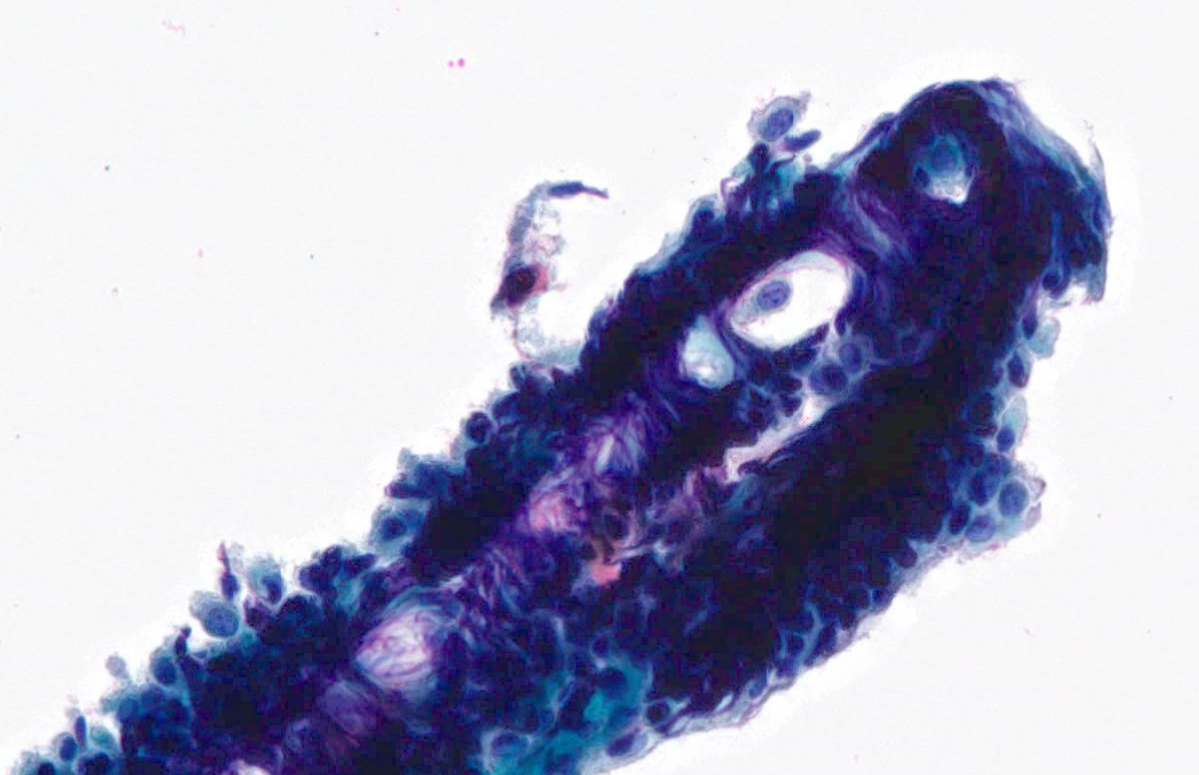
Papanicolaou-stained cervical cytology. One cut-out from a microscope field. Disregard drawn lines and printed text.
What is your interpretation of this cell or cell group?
This shows high-grade squamous intraepithelial lesion (HSIL).